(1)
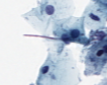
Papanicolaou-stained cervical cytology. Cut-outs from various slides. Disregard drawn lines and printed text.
Fungal organisms morphologically consistent with Candida spp. Category: organism.
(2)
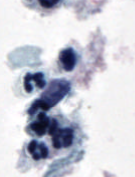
Read as neutrophil(s).
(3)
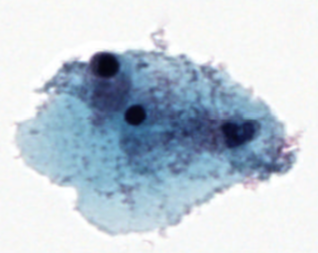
Read as superficial squamous cell(s).
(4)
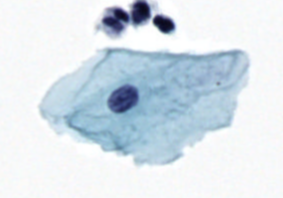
Intermediate squamous cell(s). Category: normal cellular component.
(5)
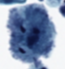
Interpretation: Gardnerella vaginalis.